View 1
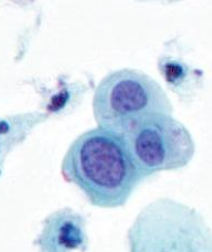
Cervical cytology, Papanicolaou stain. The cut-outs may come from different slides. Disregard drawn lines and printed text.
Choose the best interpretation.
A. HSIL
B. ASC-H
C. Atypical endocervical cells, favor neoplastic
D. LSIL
A. HSIL
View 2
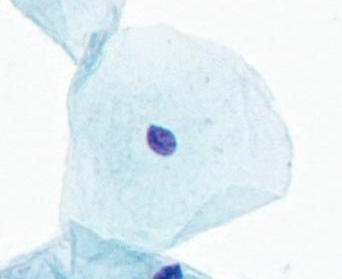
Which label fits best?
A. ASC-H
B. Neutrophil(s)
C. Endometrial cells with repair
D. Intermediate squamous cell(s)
D. Intermediate squamous cell(s)
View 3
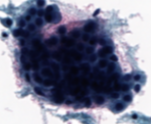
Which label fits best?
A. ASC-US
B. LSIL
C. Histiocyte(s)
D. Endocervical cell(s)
D. Endocervical cell(s)